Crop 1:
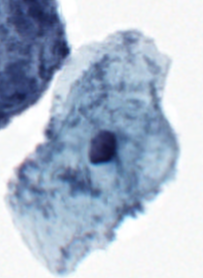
Cervical Pap test under the microscope.
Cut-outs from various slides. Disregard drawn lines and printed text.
Finding: intermediate squamous cell(s)
Category: normal cellular component
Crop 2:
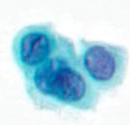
Finding: basal cell(s)
Category: normal cellular component
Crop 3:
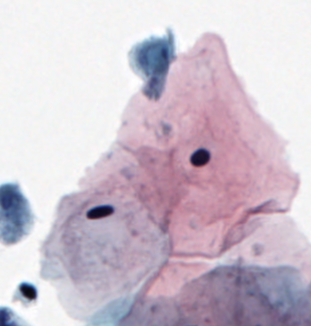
Finding: superficial squamous cell(s)
Category: normal cellular component
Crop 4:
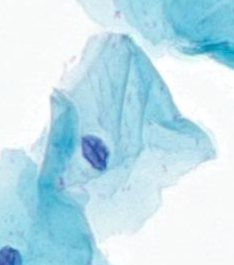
Finding: intermediate squamous cell(s)
Category: normal cellular component
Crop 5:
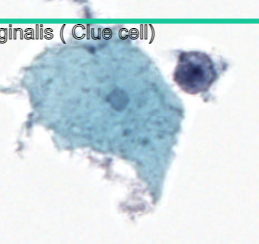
Finding: shift in flora suggestive of bacterial vaginosis
Category: organism